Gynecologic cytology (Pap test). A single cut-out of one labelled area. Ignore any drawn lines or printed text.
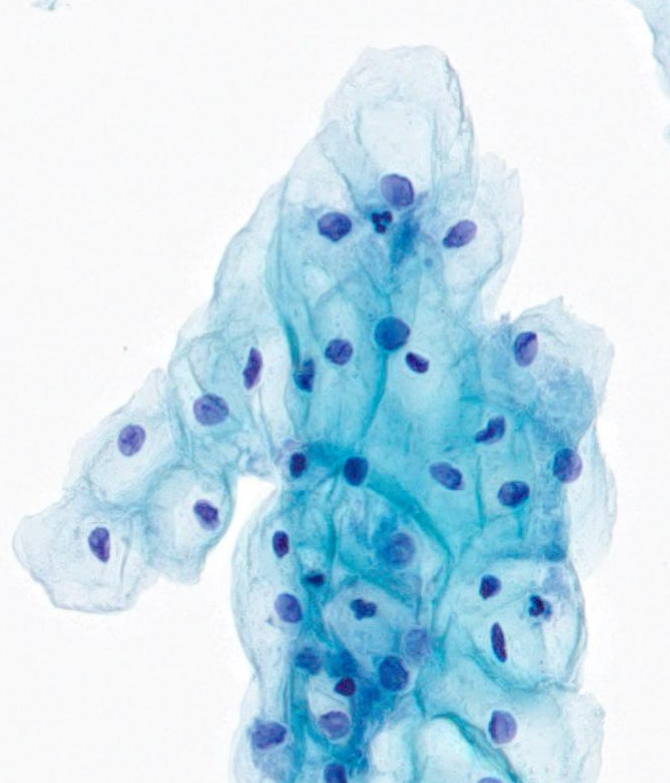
Seen here: intermediate squamous cell(s) (category: normal cellular component).